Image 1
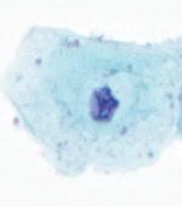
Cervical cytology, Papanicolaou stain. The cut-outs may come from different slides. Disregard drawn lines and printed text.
Finding: superficial squamous cell(s)
Category: normal cellular component
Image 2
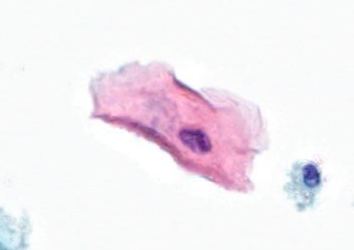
Finding: superficial squamous cell(s)
Category: normal cellular component
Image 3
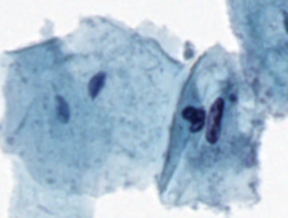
Finding: intermediate squamous cell(s)
Category: normal cellular component
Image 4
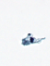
Finding: polymorphonuclear neutrophil(s)